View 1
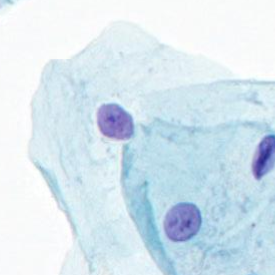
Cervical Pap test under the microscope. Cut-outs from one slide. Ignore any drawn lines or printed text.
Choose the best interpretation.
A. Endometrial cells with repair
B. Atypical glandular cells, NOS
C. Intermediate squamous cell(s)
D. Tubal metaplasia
C. Intermediate squamous cell(s)
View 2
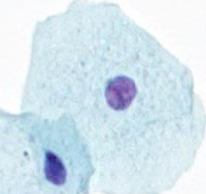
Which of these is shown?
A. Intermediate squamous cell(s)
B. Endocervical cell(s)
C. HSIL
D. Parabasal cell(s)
A. Intermediate squamous cell(s)